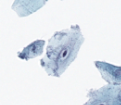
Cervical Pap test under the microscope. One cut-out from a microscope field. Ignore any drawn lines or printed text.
{"finding": "squamous cell(s) with a perinuclear halo"}